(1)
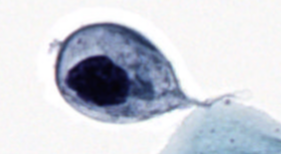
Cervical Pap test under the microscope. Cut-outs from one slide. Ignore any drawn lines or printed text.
Finding: ASC-H
Category: epithelial cell abnormality, squamous
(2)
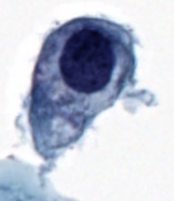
Finding: high-grade squamous intraepithelial lesion (HSIL)
Category: epithelial cell abnormality, squamous
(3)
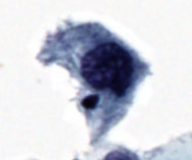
Finding: high-grade squamous intraepithelial lesion (HSIL)
Category: epithelial cell abnormality, squamous